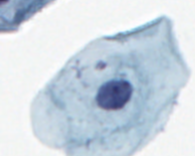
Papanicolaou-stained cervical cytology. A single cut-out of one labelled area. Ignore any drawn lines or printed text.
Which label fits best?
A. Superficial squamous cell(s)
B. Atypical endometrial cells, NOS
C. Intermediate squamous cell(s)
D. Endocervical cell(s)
C. Intermediate squamous cell(s)